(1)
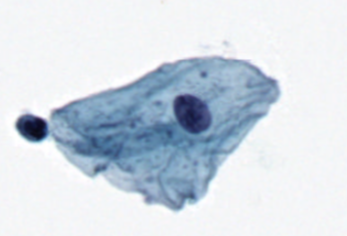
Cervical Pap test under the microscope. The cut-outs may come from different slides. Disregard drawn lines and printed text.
Finding: intermediate squamous cell(s)
Category: normal cellular component
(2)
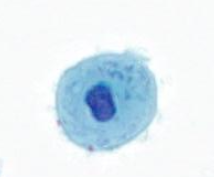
Finding: intermediate squamous cell(s)
Category: normal cellular component
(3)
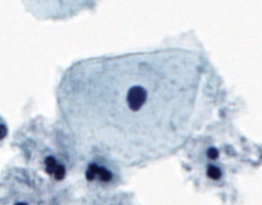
Finding: intermediate squamous cell(s)
Category: normal cellular component